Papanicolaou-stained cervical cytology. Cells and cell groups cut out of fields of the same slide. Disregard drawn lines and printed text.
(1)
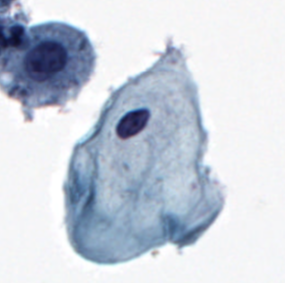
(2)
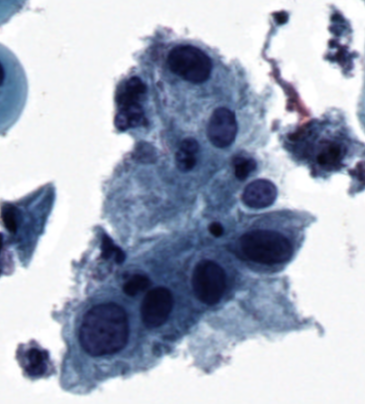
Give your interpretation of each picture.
Image 1: intermediate squamous cell(s)
Image 2: atypical squamous cells of undetermined significance (ASC-US)